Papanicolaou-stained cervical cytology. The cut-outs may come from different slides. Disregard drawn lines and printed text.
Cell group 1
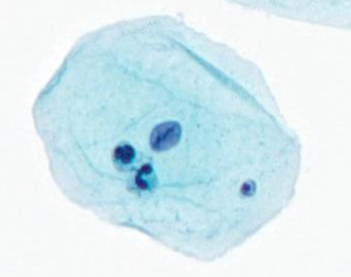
This shows intermediate squamous cell(s).
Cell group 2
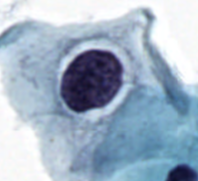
Read as LSIL.
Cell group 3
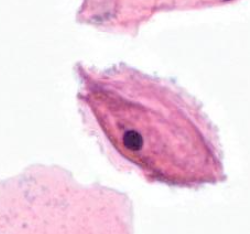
Superficial squamous cell(s).
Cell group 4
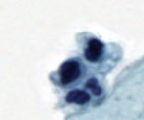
Read as neutrophil(s).